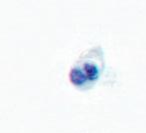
Gynecologic cytology (Pap test).
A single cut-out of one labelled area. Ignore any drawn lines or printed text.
Finding: polymorphonuclear neutrophil(s)